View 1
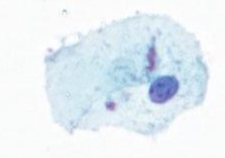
Pap test, light microscopy.
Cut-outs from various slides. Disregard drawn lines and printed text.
Finding: intermediate squamous cell(s)
Category: normal cellular component
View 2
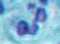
Finding: polymorphonuclear neutrophil(s)
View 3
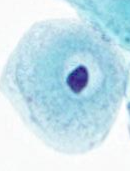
Finding: superficial squamous cell(s)
Category: normal cellular component
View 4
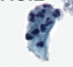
Finding: polymorphonuclear neutrophil(s)
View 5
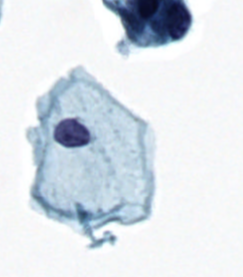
Finding: intermediate squamous cell(s)
Category: normal cellular component